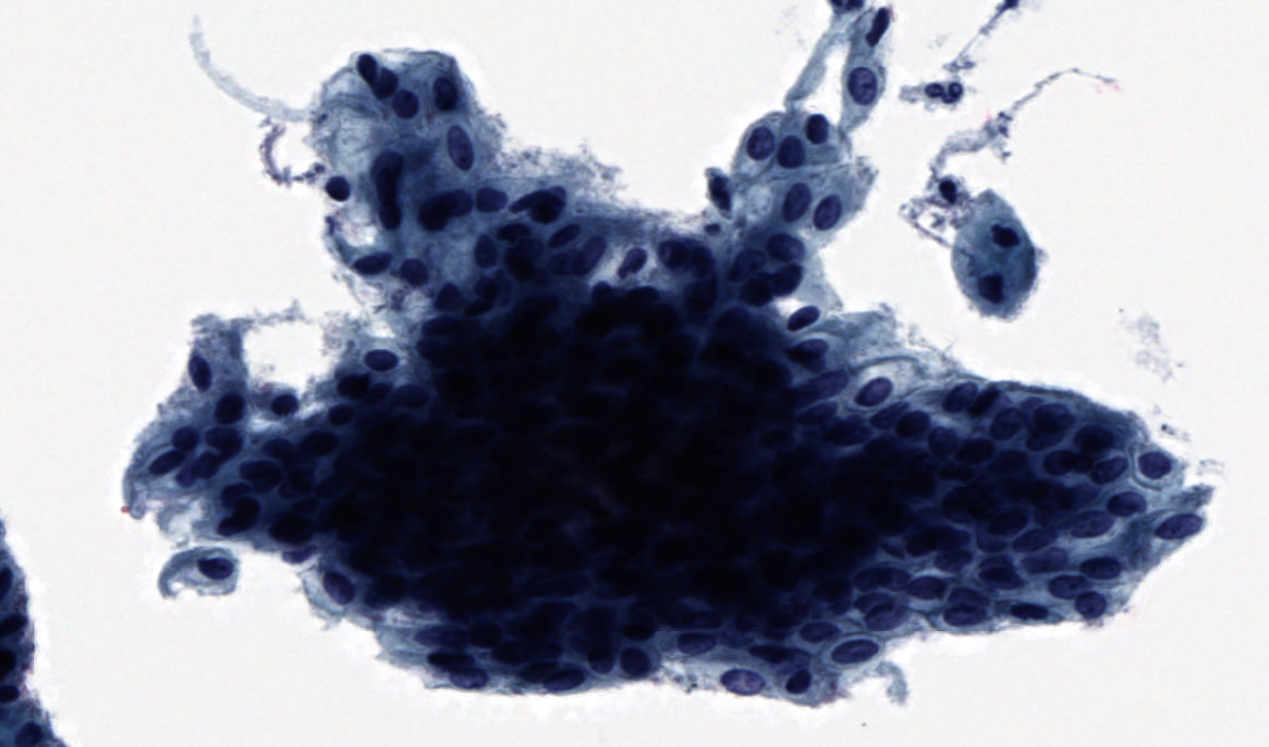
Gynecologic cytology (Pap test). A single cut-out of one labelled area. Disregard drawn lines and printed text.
This shows squamous metaplasia.